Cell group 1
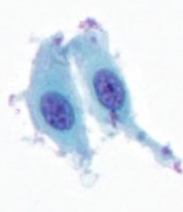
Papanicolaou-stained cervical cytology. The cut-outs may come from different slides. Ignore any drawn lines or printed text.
{"finding": "squamous metaplasia", "category": "non-neoplastic finding"}
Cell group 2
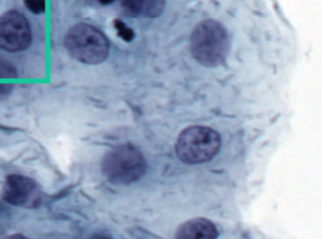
{"finding": "intermediate squamous cell(s)", "category": "normal cellular component"}
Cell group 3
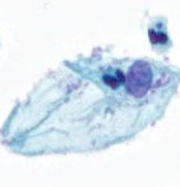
{"finding": "intermediate squamous cell(s)", "category": "normal cellular component"}